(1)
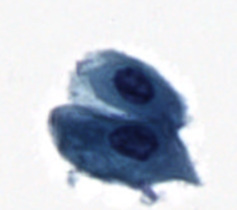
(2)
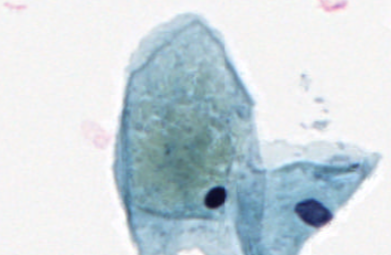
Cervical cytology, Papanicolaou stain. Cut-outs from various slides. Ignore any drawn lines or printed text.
Image 1: squamous metaplasia
Image 2: pregnancy-associated change